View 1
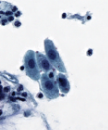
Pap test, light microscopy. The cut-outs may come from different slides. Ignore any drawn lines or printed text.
This shows squamous metaplasia.
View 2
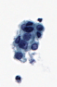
The finding here is ASC-H.
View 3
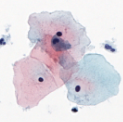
Read as superficial squamous cell(s).
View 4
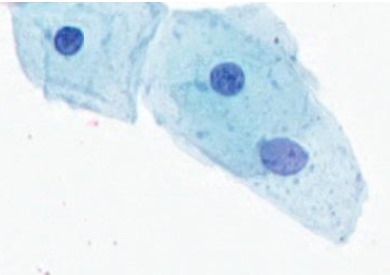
Intermediate squamous cell(s). Category: normal cellular component.
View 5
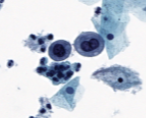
This shows ASC-H.